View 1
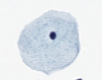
Gynecologic cytology (Pap test).
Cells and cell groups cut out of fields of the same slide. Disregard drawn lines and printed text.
Interpretation: superficial squamous cell(s).
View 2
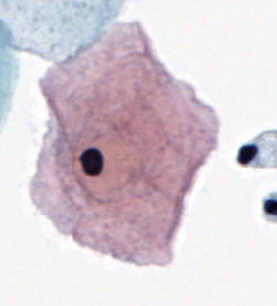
Seen here: superficial squamous cell(s) (category: normal cellular component).